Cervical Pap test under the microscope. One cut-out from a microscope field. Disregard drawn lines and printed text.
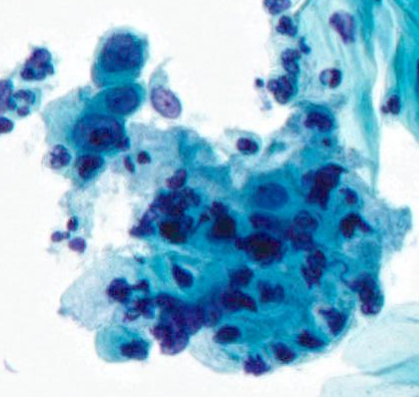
Read as squamous metaplasia.